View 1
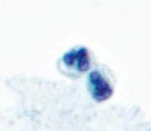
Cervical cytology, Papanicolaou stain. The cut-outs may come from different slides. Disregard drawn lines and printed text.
Interpretation: neutrophil(s).
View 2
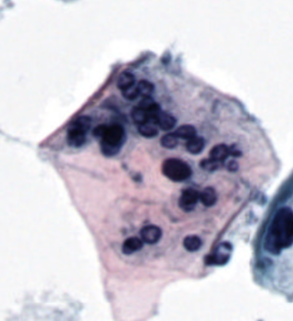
The finding here is superficial squamous cell(s).
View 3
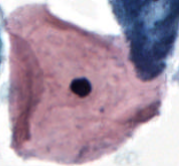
Interpretation: superficial squamous cell(s).
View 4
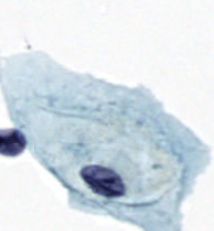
The finding here is intermediate squamous cell(s).
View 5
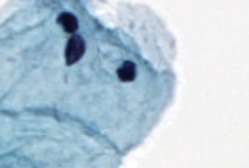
Seen here: superficial squamous cell(s) (category: normal cellular component).